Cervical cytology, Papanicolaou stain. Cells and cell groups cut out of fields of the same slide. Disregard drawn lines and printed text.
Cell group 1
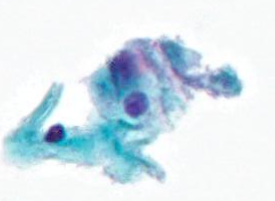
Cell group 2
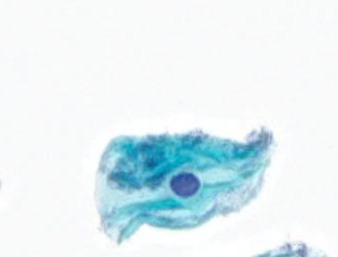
Cell group 1: Gardnerella vaginalis
Cell group 2: Gardnerella vaginalis